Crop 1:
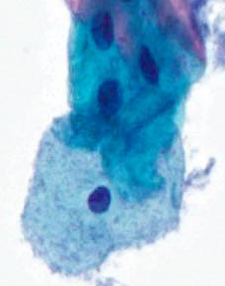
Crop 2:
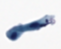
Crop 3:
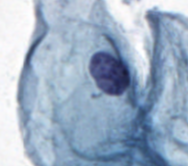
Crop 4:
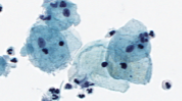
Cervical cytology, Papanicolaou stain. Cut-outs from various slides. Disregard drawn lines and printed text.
Crop 1: intermediate squamous cell(s)
Crop 2: squamous metaplasia
Crop 3: intermediate squamous cell(s)
Crop 4: intermediate squamous cell(s)